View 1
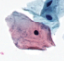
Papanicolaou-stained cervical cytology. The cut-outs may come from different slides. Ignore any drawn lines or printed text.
Read as superficial squamous cell(s).
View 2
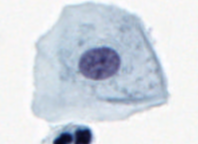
Intermediate squamous cell(s). Category: normal cellular component.
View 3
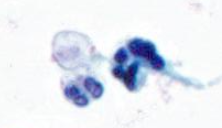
Neutrophil(s).
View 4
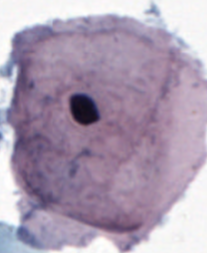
Superficial squamous cell(s).
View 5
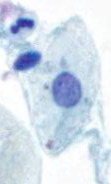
Intermediate squamous cell(s).
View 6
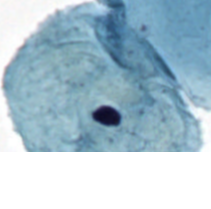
Intermediate squamous cell(s). Category: normal cellular component.
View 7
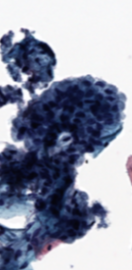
Endocervical glandular cell(s). Category: normal cellular component.
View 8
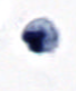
Neutrophil(s).